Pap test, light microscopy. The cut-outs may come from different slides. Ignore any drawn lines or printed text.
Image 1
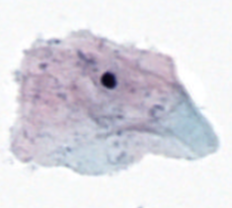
Seen here: superficial squamous cell(s) (category: normal cellular component).
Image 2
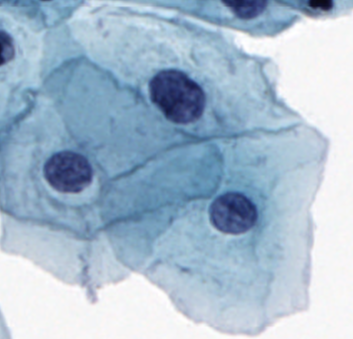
Intermediate squamous cell(s). Category: normal cellular component.
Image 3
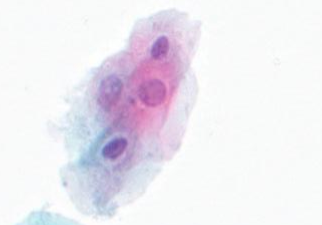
This shows squamous cell(s) with a perinuclear halo.
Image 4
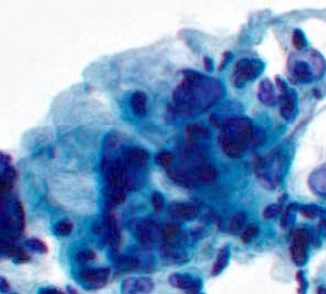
Read as endocervical glandular cell(s).
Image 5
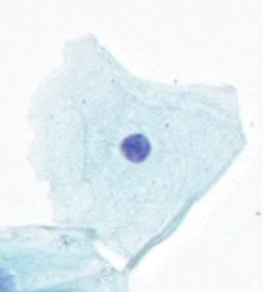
Interpretation: intermediate squamous cell(s).
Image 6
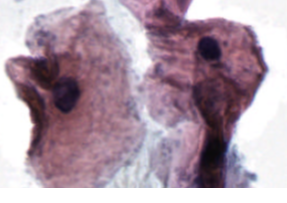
This shows superficial squamous cell(s).
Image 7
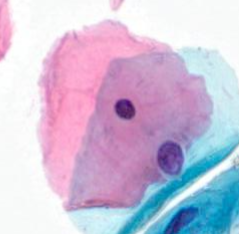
Superficial squamous cell(s). Category: normal cellular component.
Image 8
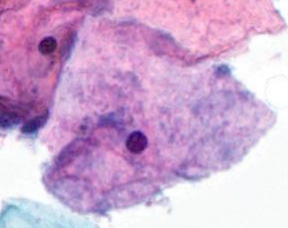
Seen here: Gardnerella vaginalis (shift in flora suggestive of bacterial vaginosis) (category: organism).